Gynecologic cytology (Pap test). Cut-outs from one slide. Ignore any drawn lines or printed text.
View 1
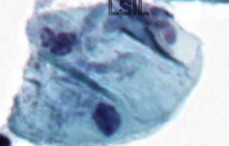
Finding: intermediate squamous cell(s)
Category: normal cellular component
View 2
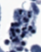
Finding: neutrophil(s)